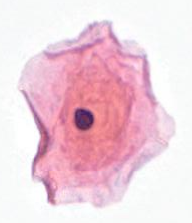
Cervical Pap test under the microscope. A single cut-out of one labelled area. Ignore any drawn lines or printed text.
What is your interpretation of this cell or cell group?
Interpretation: superficial squamous cell(s).